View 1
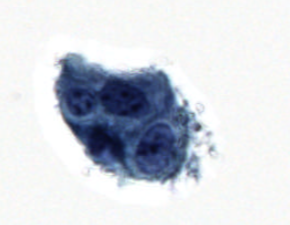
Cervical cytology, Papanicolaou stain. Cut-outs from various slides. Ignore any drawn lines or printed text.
Atypical glandular cells, favor neoplastic (AGC-FN).
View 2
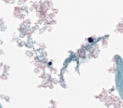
Fungal organisms morphologically consistent with Candida spp.
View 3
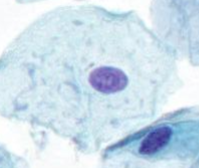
Intermediate squamous cell(s).
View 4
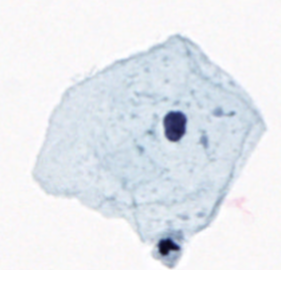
Intermediate squamous cell(s).